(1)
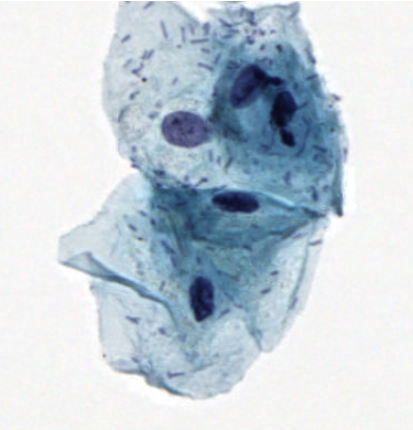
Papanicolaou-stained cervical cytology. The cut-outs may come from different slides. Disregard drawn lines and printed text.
Interpretation: intermediate squamous cell(s).
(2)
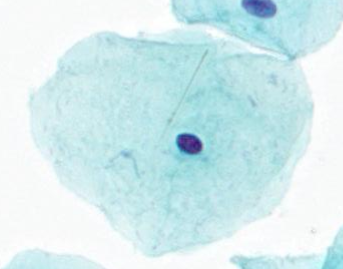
Read as superficial squamous cell(s).
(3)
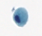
Interpretation: parabasal cell(s).
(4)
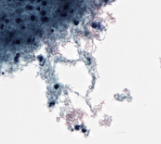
This shows fungal organisms morphologically consistent with Candida spp.
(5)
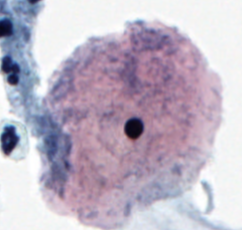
The finding here is superficial squamous cell(s).